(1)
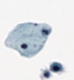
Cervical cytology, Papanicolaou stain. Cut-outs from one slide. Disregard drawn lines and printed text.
The finding here is superficial squamous cell(s).
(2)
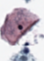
Superficial squamous cell(s).
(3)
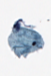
Superficial squamous cell(s).
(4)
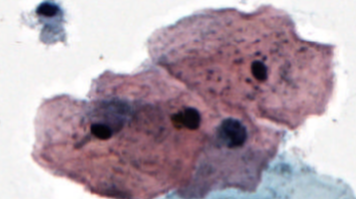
Superficial squamous cell(s).